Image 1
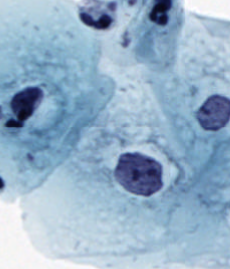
Gynecologic cytology (Pap test).
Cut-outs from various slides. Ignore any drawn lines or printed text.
Squamous cell(s) with a perinuclear halo.
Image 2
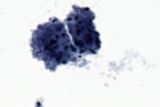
Interpretation: neutrophil(s).
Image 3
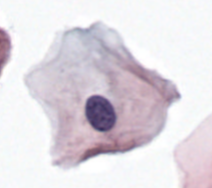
Interpretation: superficial squamous cell(s).
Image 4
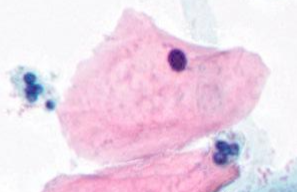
The finding here is superficial squamous cell(s).